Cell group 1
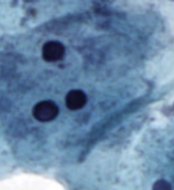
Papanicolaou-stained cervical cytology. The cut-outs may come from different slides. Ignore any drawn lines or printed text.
Finding: superficial squamous cell(s)
Category: normal cellular component
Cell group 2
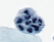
Finding: polymorphonuclear neutrophil(s)
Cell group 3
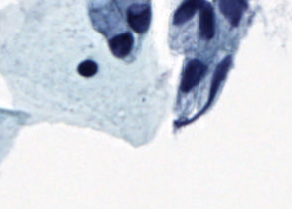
Finding: intermediate squamous cell(s)
Category: normal cellular component
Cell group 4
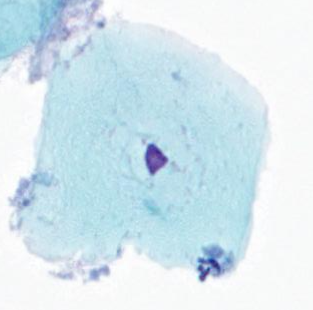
Finding: superficial squamous cell(s)
Category: normal cellular component
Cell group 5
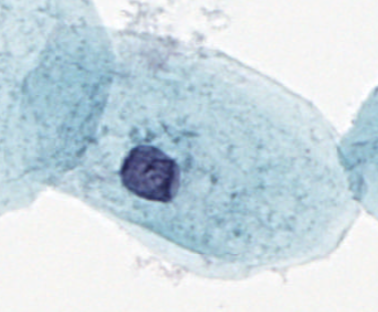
Finding: intermediate squamous cell(s)
Category: normal cellular component